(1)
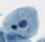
Papanicolaou-stained cervical cytology.
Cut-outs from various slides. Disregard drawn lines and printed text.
{"finding": "intermediate squamous cell(s)", "category": "normal cellular component"}
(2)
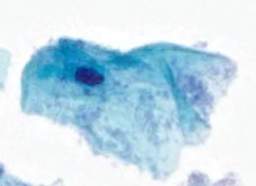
{"finding": "Gardnerella vaginalis", "category": "organism"}
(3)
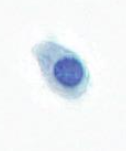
{"finding": "parabasal cell(s)", "category": "normal cellular component"}